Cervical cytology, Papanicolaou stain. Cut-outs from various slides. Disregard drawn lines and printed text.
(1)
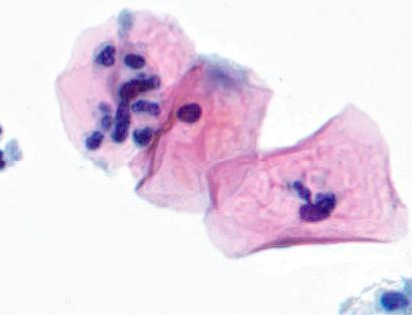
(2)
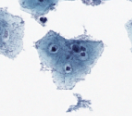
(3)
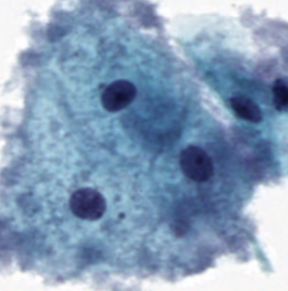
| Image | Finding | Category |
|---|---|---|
| 1 | superficial squamous cell(s) | normal cellular component |
| 2 | squamous cell(s) with a perinuclear halo | - |
| 3 | shift in flora suggestive of bacterial vaginosis | organism |